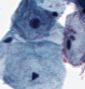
Papanicolaou-stained cervical cytology.
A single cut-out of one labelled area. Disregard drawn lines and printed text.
This shows intermediate squamous cell(s).